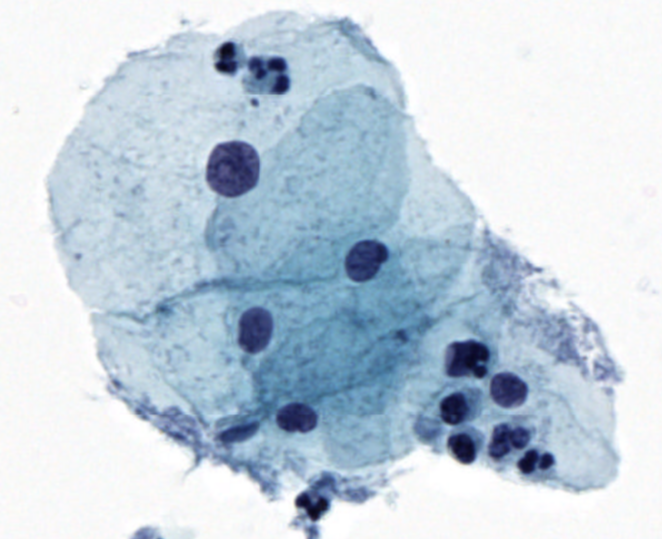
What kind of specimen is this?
Cervical cytology, Papanicolaou stain.
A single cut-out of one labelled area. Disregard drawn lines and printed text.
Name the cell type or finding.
Read as intermediate squamous cell(s).